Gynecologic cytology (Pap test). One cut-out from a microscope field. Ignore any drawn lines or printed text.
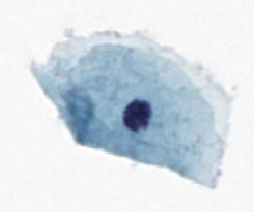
The finding here is intermediate squamous cell(s).